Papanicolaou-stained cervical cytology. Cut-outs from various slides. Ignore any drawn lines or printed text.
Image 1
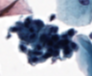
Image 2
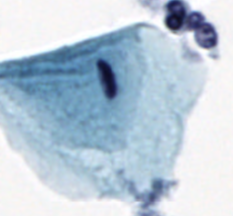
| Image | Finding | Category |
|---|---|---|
| 1 | endocervical cell(s) | normal cellular component |
| 2 | superficial squamous cell(s) | normal cellular component |